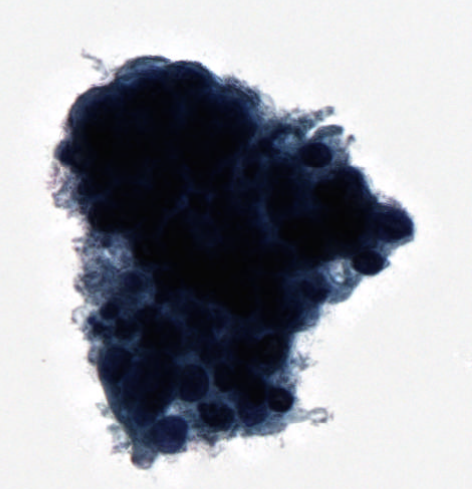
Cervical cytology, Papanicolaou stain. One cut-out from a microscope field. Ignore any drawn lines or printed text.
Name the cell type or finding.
This shows atypical glandular cells, NOS.